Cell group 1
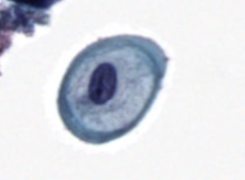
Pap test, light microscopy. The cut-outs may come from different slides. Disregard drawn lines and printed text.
The finding here is atypical squamous cells of undetermined significance (ASC-US).
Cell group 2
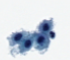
Squamous metaplasia.
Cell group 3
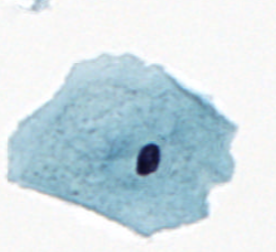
Seen here: superficial squamous cell(s) (category: normal cellular component).
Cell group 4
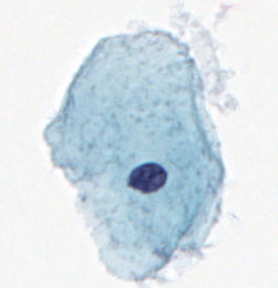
The finding here is intermediate squamous cell(s).
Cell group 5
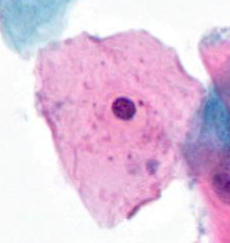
This shows superficial squamous cell(s).
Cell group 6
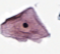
Interpretation: superficial squamous cell(s).